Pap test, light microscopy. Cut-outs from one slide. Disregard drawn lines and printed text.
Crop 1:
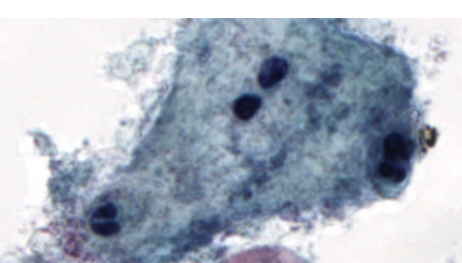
Finding: superficial squamous cell(s)
Category: normal cellular component
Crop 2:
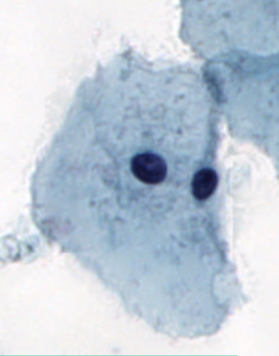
Finding: superficial squamous cell(s)
Category: normal cellular component
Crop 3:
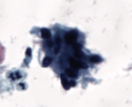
Finding: atypical endocervical cells, favor neoplastic
Category: epithelial cell abnormality, glandular
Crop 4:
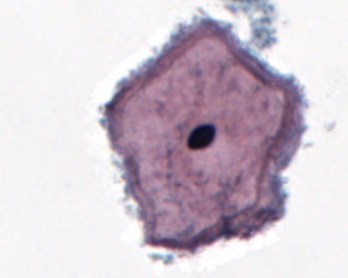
Finding: superficial squamous cell(s)
Category: normal cellular component
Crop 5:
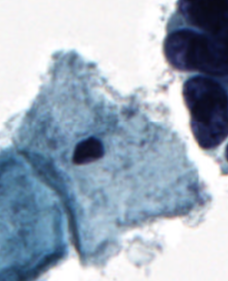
Finding: superficial squamous cell(s)
Category: normal cellular component
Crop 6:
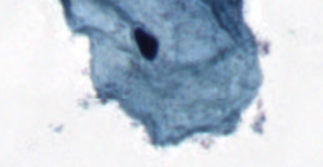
Finding: superficial squamous cell(s)
Category: normal cellular component
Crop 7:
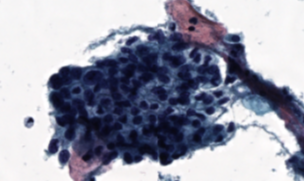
Finding: endocervical cell(s)
Category: normal cellular component
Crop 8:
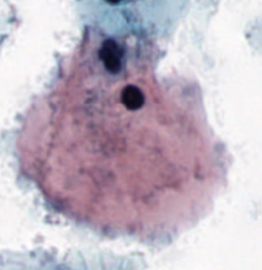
Finding: superficial squamous cell(s)
Category: normal cellular component